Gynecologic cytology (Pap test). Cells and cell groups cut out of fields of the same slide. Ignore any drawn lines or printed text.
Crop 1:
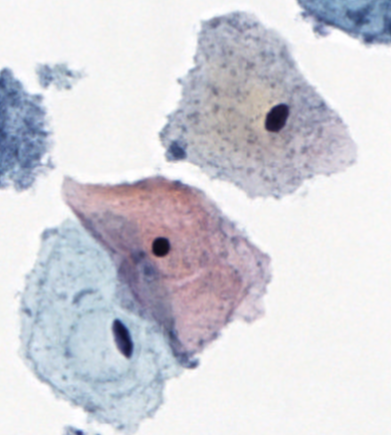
The finding here is superficial squamous cell(s).
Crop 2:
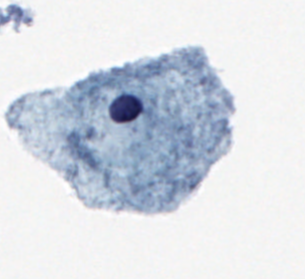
Intermediate squamous cell(s). Category: normal cellular component.
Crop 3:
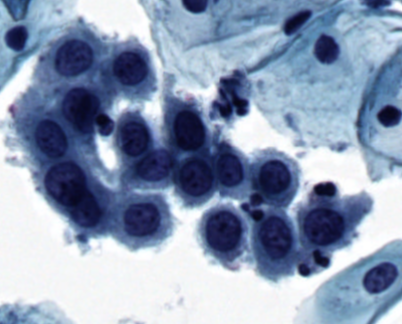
The finding here is squamous metaplasia.
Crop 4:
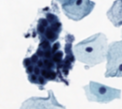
Interpretation: endocervical cell(s).
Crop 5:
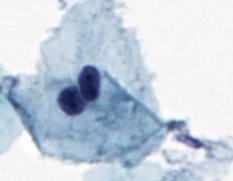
Intermediate squamous cell(s). Category: normal cellular component.